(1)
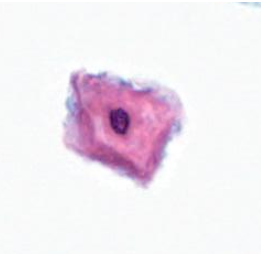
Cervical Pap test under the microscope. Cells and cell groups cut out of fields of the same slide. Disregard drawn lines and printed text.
Interpretation: superficial squamous cell(s).
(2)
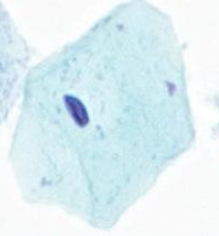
Superficial squamous cell(s).
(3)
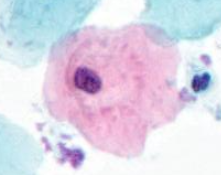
Superficial squamous cell(s). Category: normal cellular component.
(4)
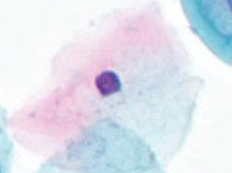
This shows superficial squamous cell(s).